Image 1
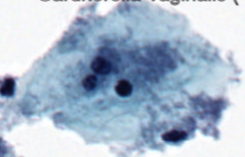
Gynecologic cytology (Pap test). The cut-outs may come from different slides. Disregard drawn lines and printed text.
Read as Gardnerella vaginalis.
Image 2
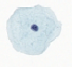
The finding here is superficial squamous cell(s).